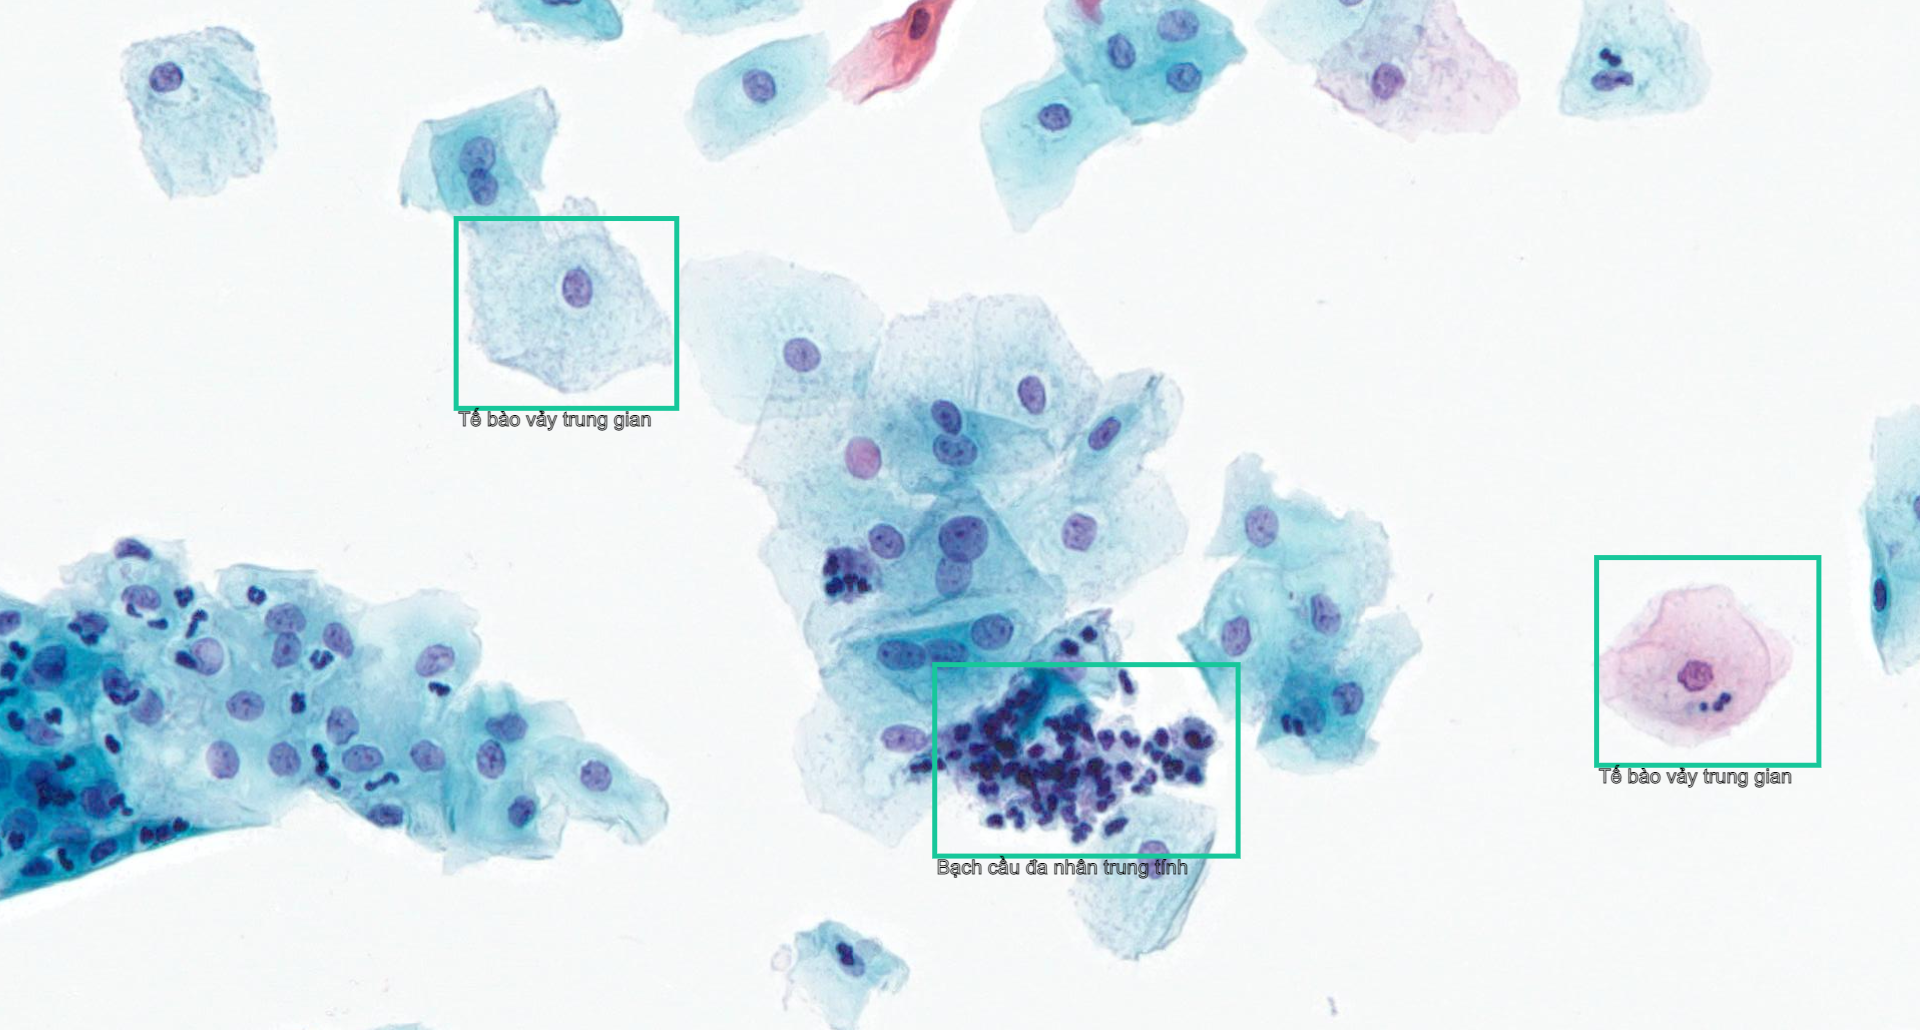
Cervical Pap test under the microscope.
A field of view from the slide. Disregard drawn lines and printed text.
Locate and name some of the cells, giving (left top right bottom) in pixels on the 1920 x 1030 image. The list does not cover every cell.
- (101 17 315 204): intermediate squamous cell(s)
- (333 572 503 731): intermediate squamous cell(s)
- (456 219 677 408): intermediate squamous cell(s)
- (935 665 1238 856): polymorphonuclear neutrophil(s)
- (964 63 1168 238): intermediate squamous cell(s)
- (1306 11 1528 155): intermediate squamous cell(s)
- (1597 558 1819 765): keratotic change